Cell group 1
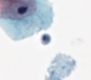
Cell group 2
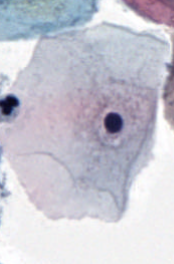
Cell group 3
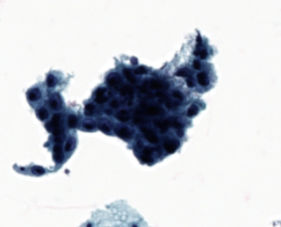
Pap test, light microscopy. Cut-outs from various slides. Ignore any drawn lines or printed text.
Cell group 1: Trichomonas vaginalis
Cell group 2: superficial squamous cell(s)
Cell group 3: endocervical glandular cell(s)